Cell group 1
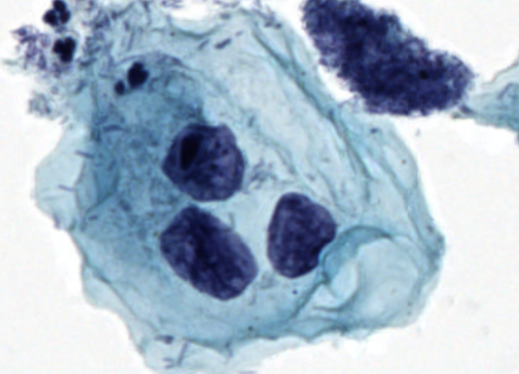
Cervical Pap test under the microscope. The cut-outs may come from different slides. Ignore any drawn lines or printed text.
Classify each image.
Interpretation: low-grade squamous intraepithelial lesion (LSIL).
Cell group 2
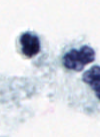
Interpretation: neutrophil(s).
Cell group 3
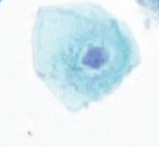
The finding here is squamous cell(s) with a perinuclear halo.
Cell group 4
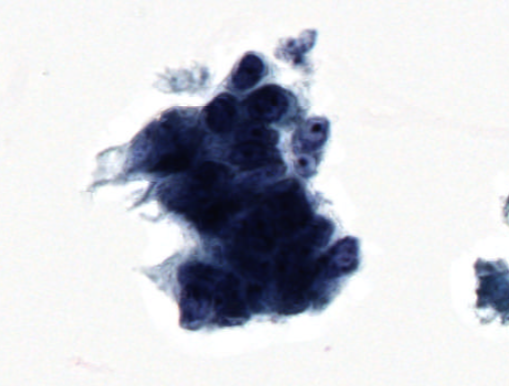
Read as atypical glandular cells, favor neoplastic (AGC-FN).
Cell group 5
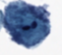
Read as Gardnerella vaginalis (shift in flora suggestive of bacterial vaginosis).